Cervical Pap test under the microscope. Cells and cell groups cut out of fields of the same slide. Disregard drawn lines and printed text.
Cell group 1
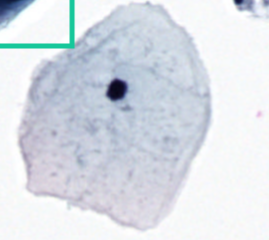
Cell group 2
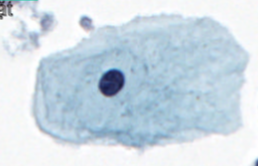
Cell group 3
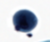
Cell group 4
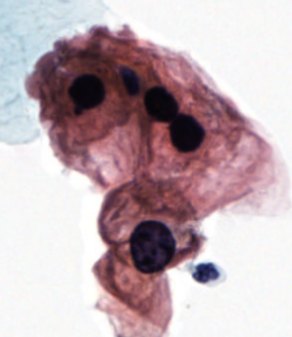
Cell group 1: superficial squamous cell(s)
Cell group 2: intermediate squamous cell(s)
Cell group 3: parabasal cell(s)
Cell group 4: LSIL